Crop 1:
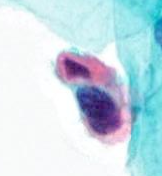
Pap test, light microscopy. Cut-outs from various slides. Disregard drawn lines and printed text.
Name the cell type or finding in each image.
Read as atypical squamous cells, cannot exclude HSIL (ASC-H).
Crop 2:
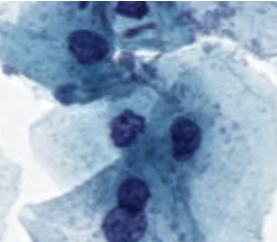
Read as Candida spp.
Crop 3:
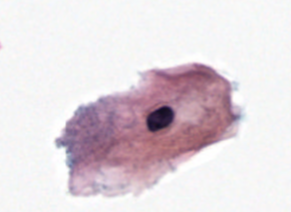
Superficial squamous cell(s).
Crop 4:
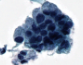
Seen here: endocervical cell(s) (category: normal cellular component).